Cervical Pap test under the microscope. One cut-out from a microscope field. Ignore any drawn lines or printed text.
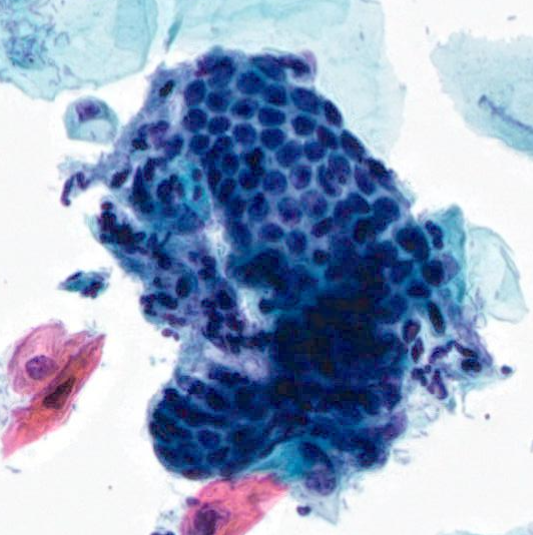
Read as endocervical cell(s).